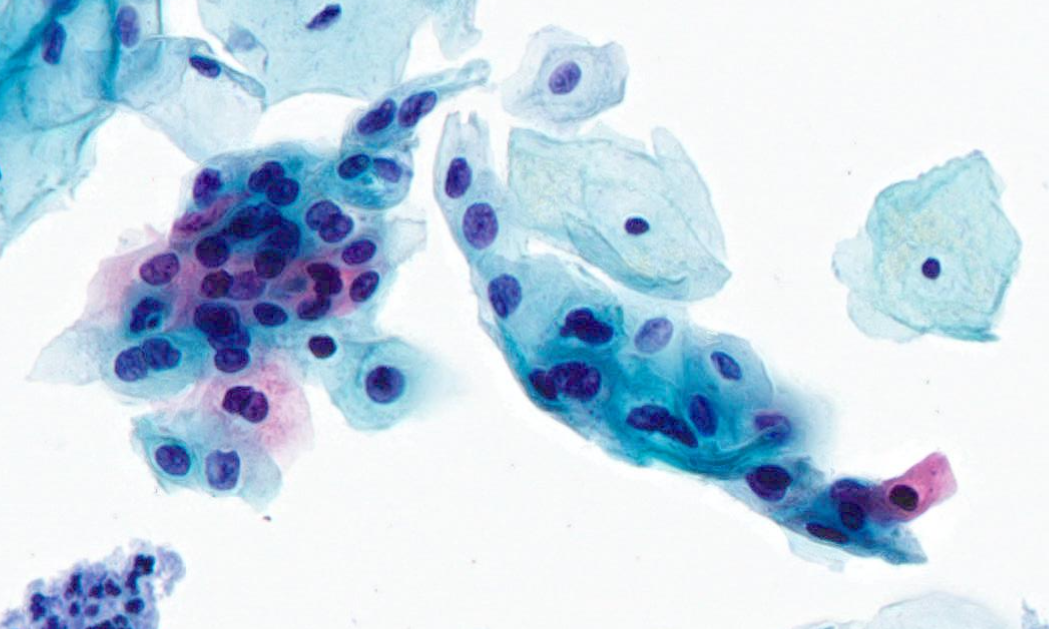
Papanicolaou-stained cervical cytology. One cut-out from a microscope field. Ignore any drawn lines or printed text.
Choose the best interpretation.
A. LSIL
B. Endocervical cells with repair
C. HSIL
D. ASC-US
D. ASC-US